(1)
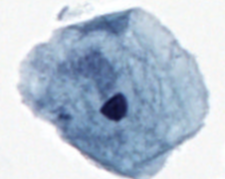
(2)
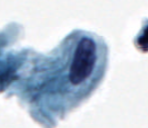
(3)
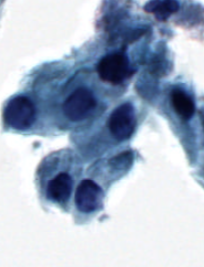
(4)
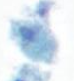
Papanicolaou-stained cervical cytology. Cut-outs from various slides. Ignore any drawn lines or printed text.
Image 1: superficial squamous cell(s)
Image 2: squamous metaplasia
Image 3: endocervical glandular cell(s)
Image 4: Trichomonas vaginalis